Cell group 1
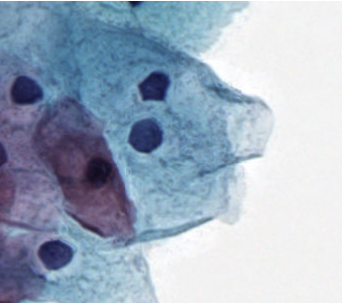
Cervical cytology, Papanicolaou stain.
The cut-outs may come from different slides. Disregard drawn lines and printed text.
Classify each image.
Intermediate squamous cell(s). Category: normal cellular component.
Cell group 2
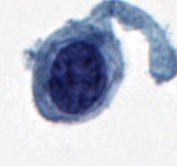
Atypical squamous cells, cannot exclude HSIL (ASC-H).
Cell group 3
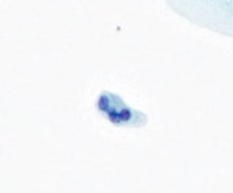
Neutrophil(s).
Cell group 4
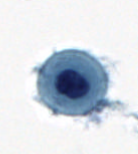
Read as parabasal cell(s).
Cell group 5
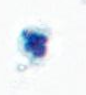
Read as neutrophil(s).
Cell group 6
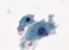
Read as parabasal cell(s).
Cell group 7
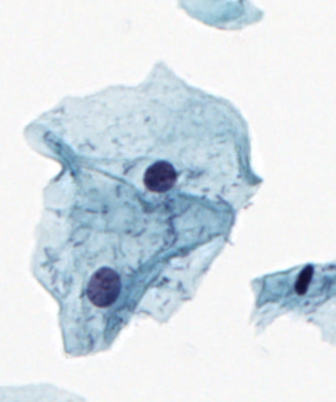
Interpretation: intermediate squamous cell(s).
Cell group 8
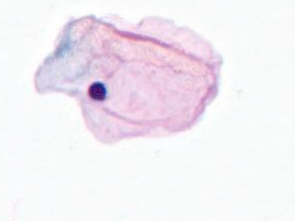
Superficial squamous cell(s).